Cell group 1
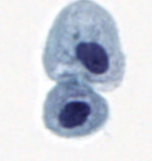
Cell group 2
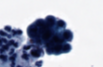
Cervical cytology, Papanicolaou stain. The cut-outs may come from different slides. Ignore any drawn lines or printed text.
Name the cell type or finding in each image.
Cell group 1: squamous metaplasia
Cell group 2: atypical endocervical cells, favor neoplastic